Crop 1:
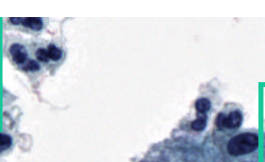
Cervical Pap test under the microscope.
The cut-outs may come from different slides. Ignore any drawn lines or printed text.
Finding: neutrophil(s)
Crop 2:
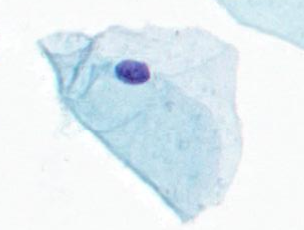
Finding: intermediate squamous cell(s)
Category: normal cellular component
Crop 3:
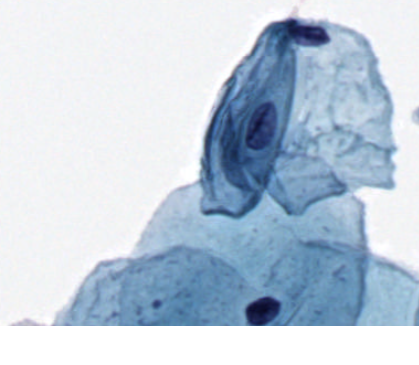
Finding: intermediate squamous cell(s)
Category: normal cellular component
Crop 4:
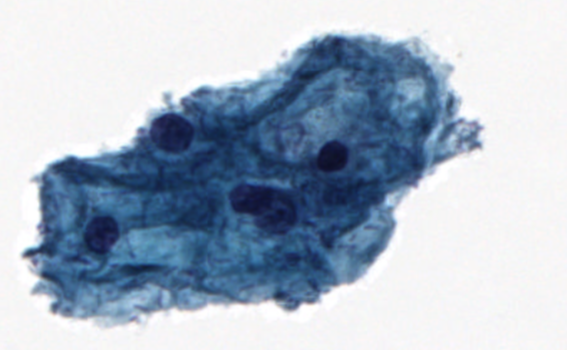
Finding: Gardnerella vaginalis
Category: organism